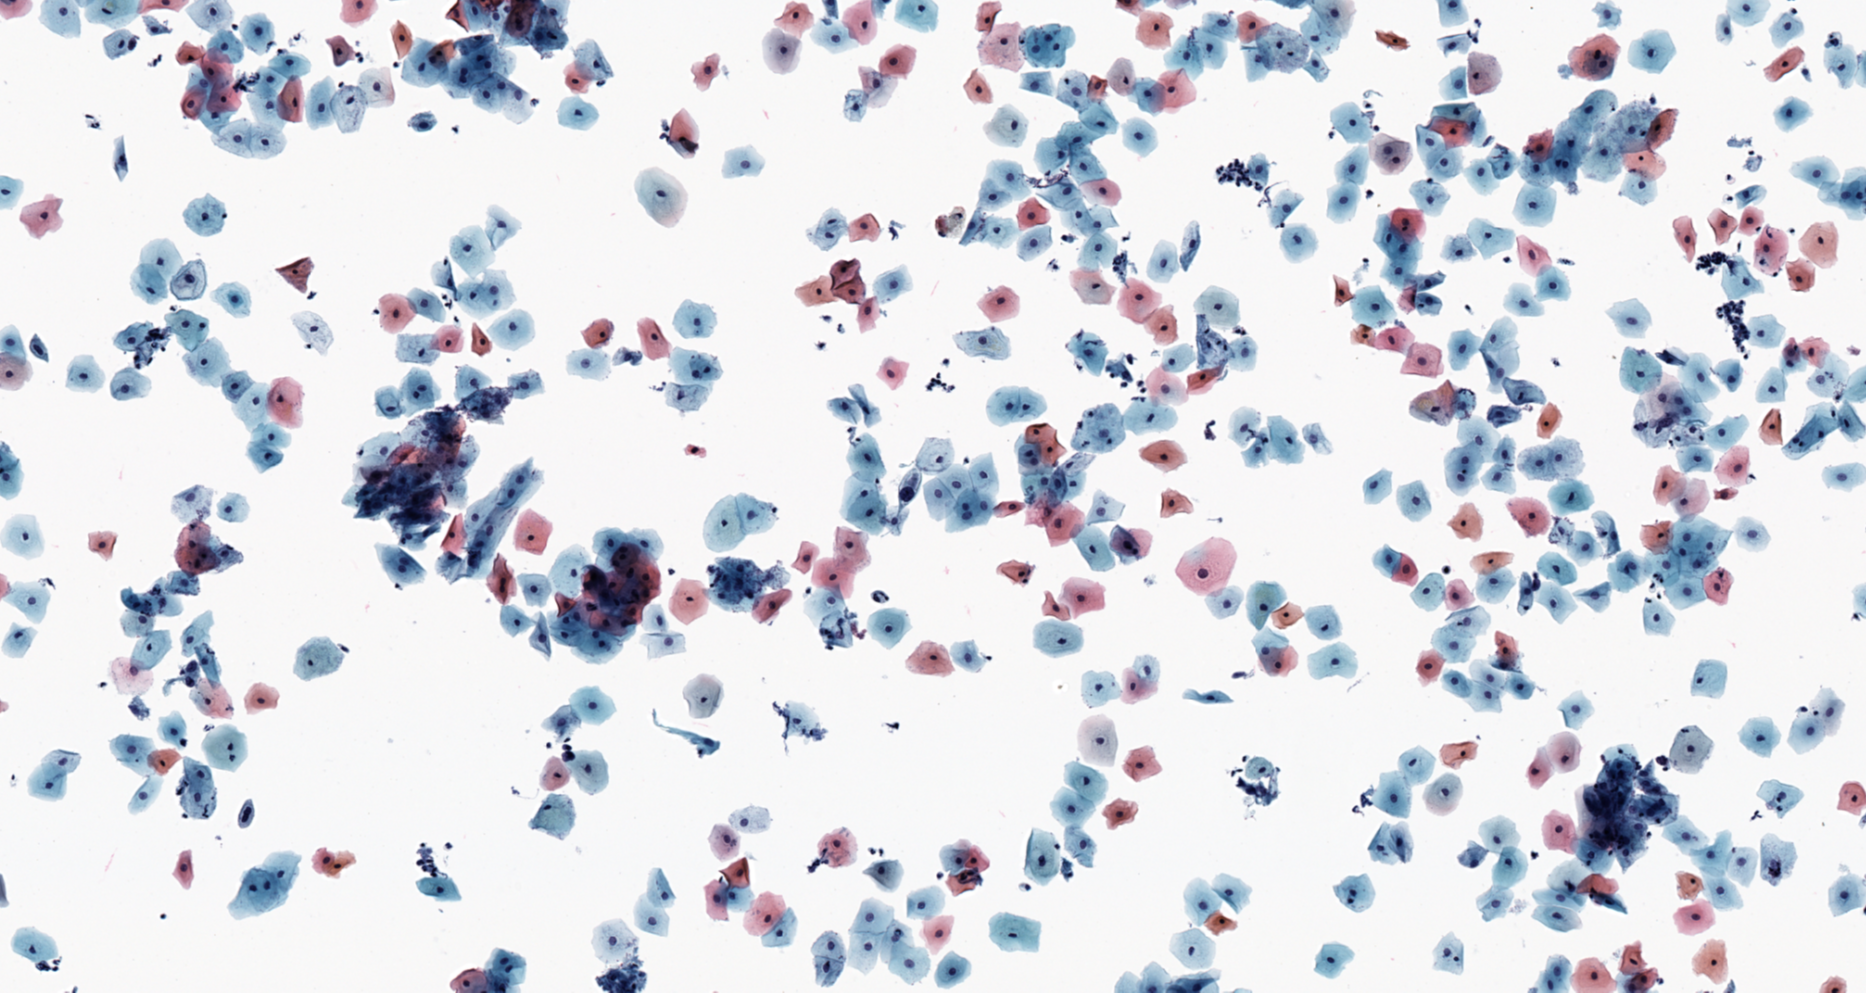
Pap test, light microscopy.
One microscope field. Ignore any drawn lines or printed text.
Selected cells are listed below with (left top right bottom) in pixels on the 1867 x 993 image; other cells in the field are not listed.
HSIL at (887 455 929 521)